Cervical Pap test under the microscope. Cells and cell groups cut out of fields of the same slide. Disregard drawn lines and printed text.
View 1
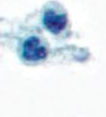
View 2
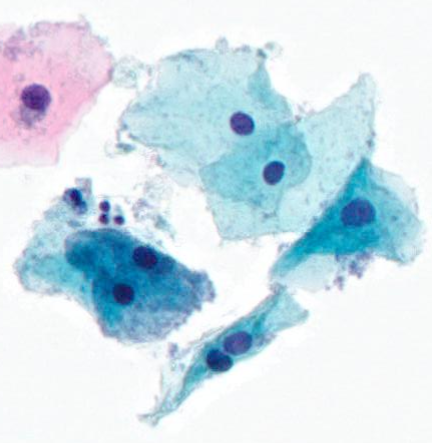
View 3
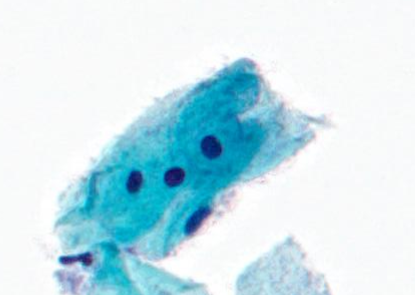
{"view_1": "neutrophil(s)", "view_2": "Gardnerella vaginalis", "view_3": "intermediate squamous cell(s)"}